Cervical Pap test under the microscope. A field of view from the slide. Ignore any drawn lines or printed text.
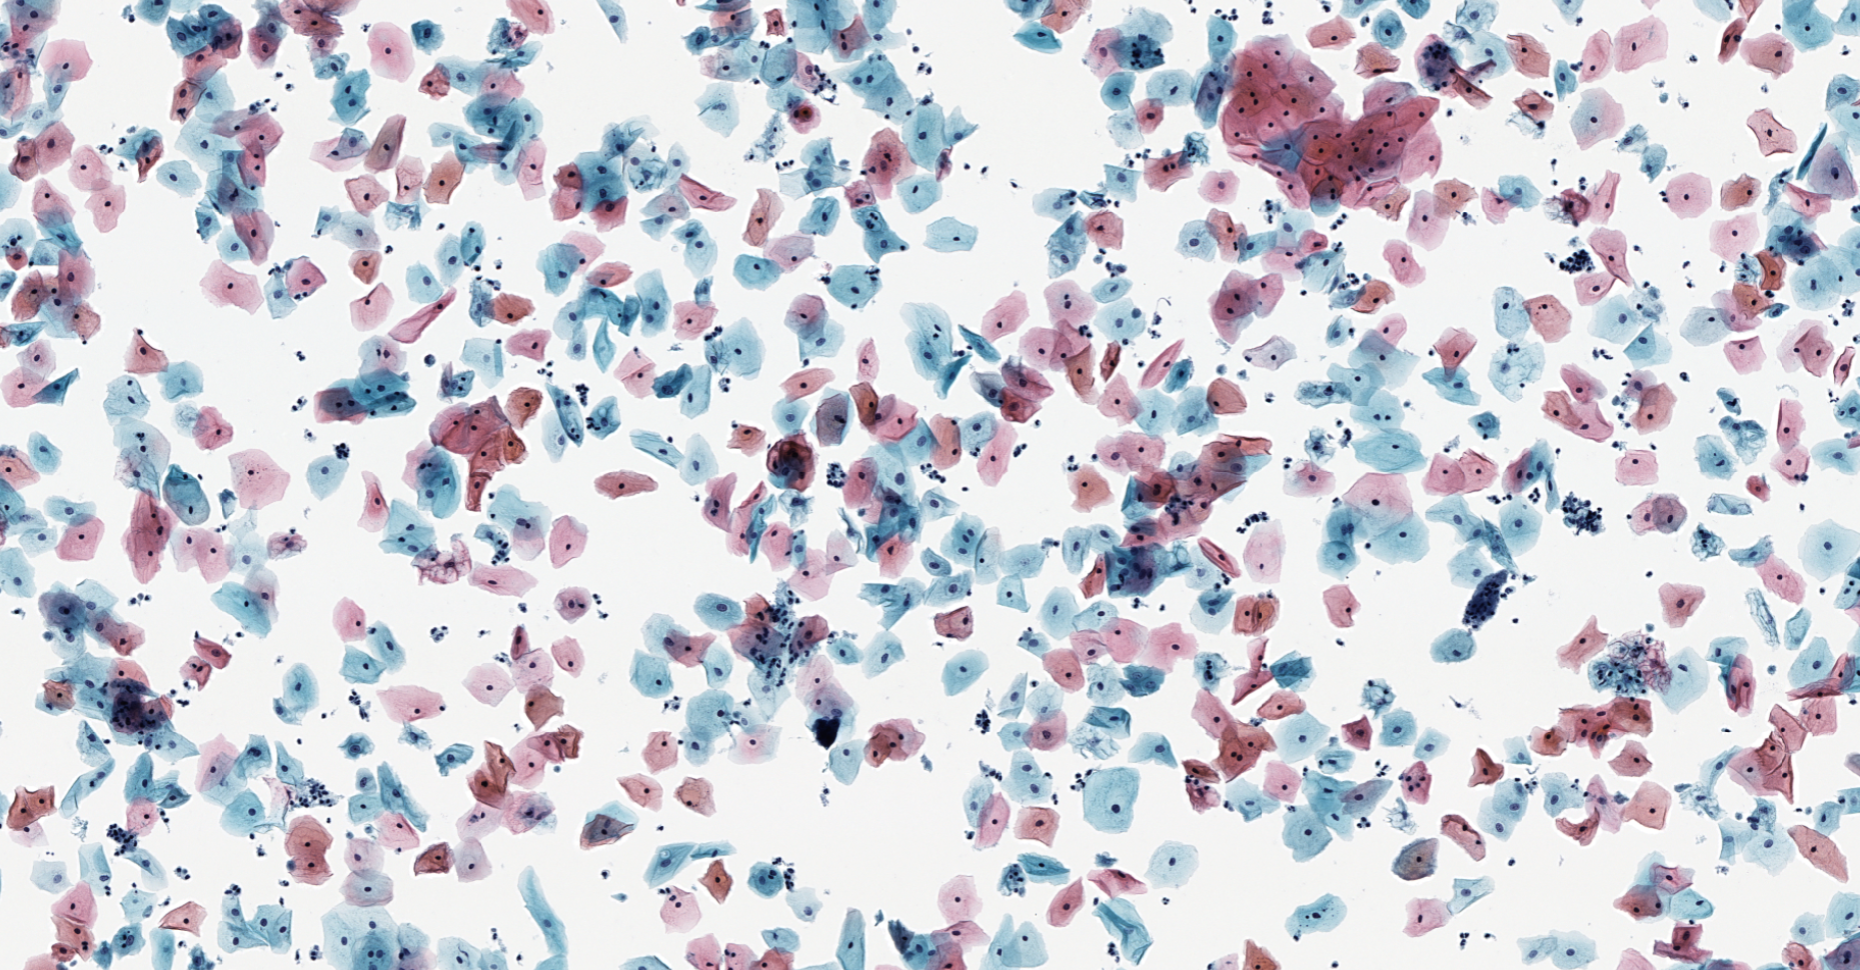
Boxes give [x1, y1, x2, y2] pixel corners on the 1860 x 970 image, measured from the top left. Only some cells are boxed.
Intermediate squamous cell(s) at [780, 384, 1063, 624]